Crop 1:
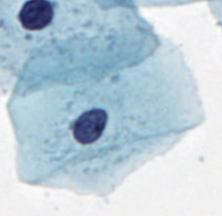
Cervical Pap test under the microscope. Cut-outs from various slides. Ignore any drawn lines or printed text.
Intermediate squamous cell(s). Category: normal cellular component.
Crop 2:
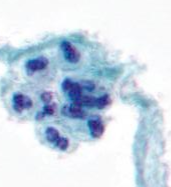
The finding here is polymorphonuclear neutrophil(s).
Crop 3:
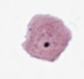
Superficial squamous cell(s).
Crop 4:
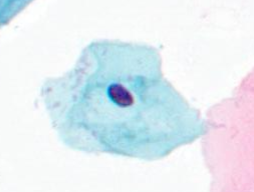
Superficial squamous cell(s). Category: normal cellular component.
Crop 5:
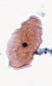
Seen here: superficial squamous cell(s) (category: normal cellular component).
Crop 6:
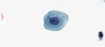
The finding here is squamous metaplasia.
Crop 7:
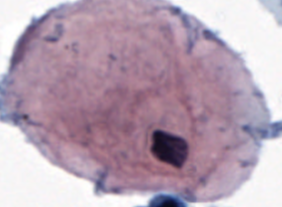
Superficial squamous cell(s).
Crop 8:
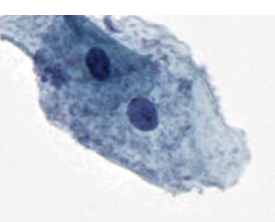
The finding here is intermediate squamous cell(s).